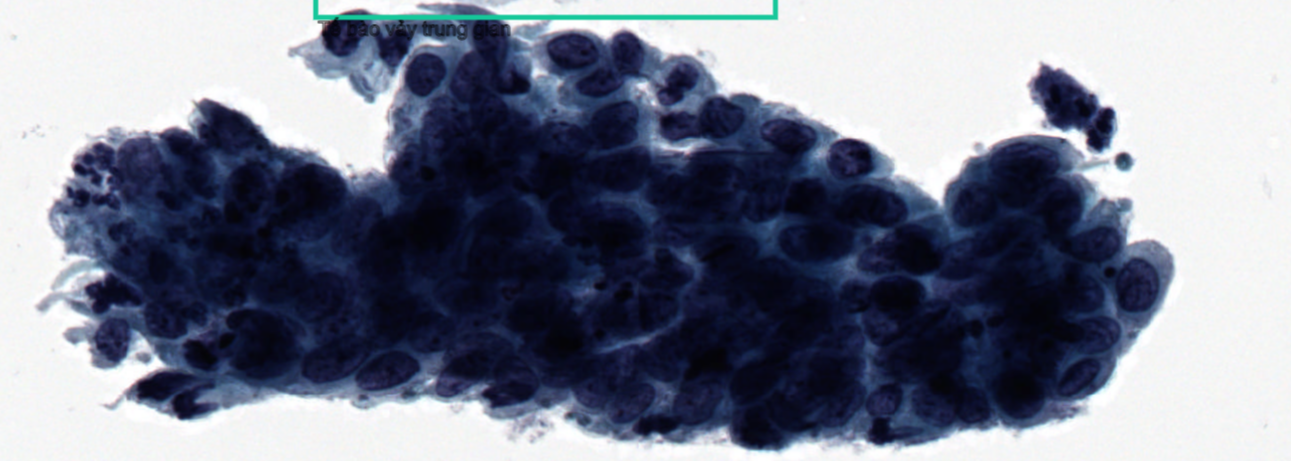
Gynecologic cytology (Pap test).
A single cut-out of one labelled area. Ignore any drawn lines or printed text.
Finding: endocervical cell(s)
Category: normal cellular component